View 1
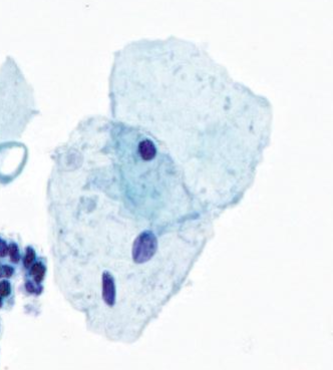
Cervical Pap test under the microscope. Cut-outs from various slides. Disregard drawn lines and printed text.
Finding: intermediate squamous cell(s)
Category: normal cellular component
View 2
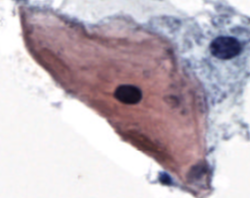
Finding: superficial squamous cell(s)
Category: normal cellular component
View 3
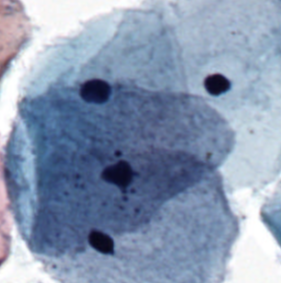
Finding: superficial squamous cell(s)
Category: normal cellular component